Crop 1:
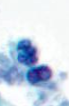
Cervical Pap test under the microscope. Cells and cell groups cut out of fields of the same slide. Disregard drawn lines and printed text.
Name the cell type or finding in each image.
The finding here is neutrophil(s).
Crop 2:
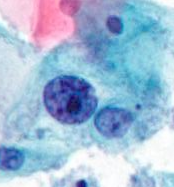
This shows low-grade squamous intraepithelial lesion (LSIL).
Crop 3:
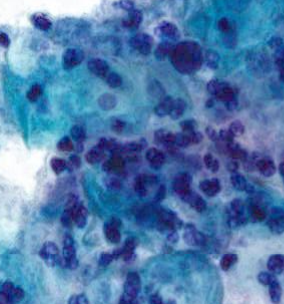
This shows neutrophil(s).
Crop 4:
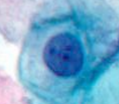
This shows low-grade squamous intraepithelial lesion (LSIL).